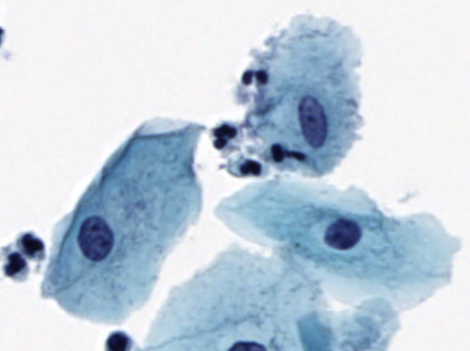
Cervical cytology, Papanicolaou stain.
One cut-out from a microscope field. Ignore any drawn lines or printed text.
Finding: intermediate squamous cell(s)
Category: normal cellular component